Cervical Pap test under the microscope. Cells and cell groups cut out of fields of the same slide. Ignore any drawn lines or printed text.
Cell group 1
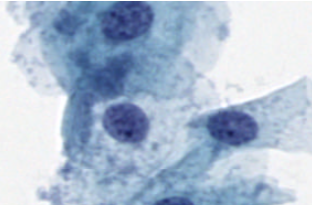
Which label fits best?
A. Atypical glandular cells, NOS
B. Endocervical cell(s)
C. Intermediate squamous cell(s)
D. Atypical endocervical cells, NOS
C. Intermediate squamous cell(s)
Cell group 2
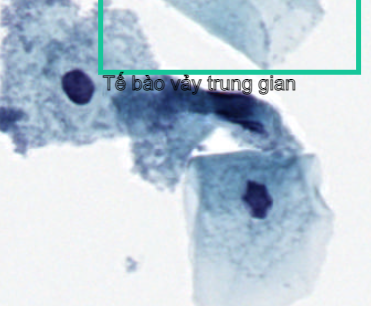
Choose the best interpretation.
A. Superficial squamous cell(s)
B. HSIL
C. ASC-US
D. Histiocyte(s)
A. Superficial squamous cell(s)
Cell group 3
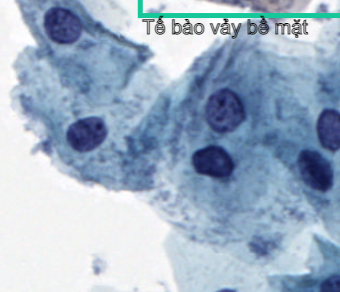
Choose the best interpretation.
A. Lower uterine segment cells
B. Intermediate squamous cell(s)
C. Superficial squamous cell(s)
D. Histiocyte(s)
B. Intermediate squamous cell(s)